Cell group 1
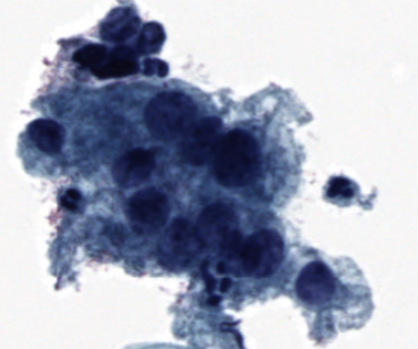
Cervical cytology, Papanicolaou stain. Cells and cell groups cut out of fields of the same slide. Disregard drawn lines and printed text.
Endocervical cell(s). Category: normal cellular component.
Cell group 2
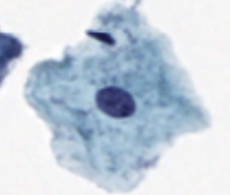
Read as intermediate squamous cell(s).